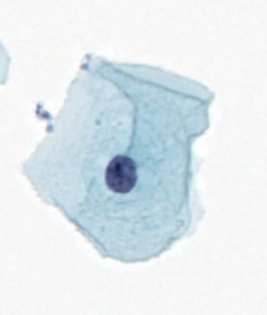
Papanicolaou-stained cervical cytology.
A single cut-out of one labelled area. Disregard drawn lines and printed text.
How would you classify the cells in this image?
Interpretation: intermediate squamous cell(s).